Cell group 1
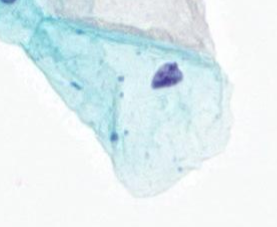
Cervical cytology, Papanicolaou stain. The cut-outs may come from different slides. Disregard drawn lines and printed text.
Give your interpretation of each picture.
Seen here: intermediate squamous cell(s) (category: normal cellular component).
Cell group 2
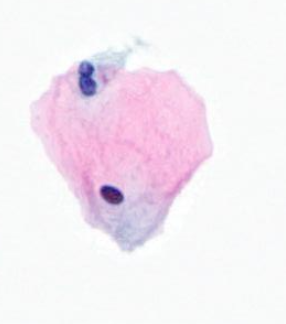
Superficial squamous cell(s).
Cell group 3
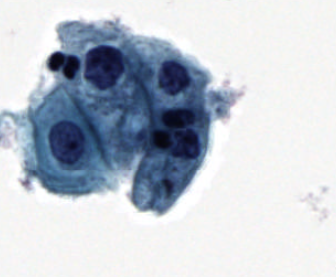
Read as ASC-H.
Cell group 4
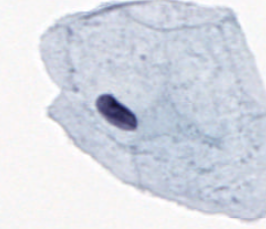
Interpretation: intermediate squamous cell(s).